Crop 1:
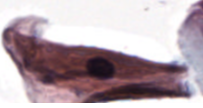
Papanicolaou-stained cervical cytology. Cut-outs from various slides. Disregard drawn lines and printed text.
Seen here: superficial squamous cell(s) (category: normal cellular component).
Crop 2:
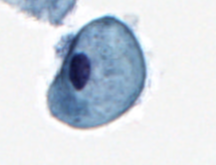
The finding here is intermediate squamous cell(s).
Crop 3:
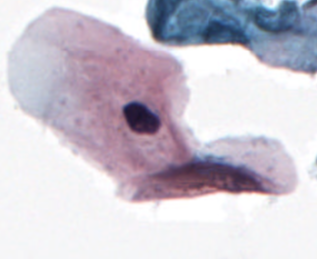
Seen here: superficial squamous cell(s) (category: normal cellular component).
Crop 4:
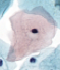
Superficial squamous cell(s).
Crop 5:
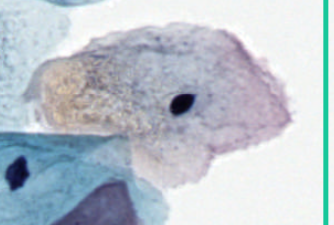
Read as superficial squamous cell(s).
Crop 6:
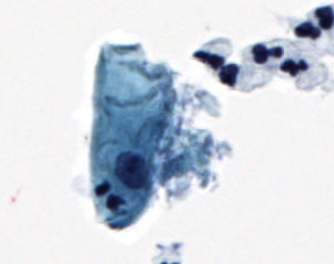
Read as intermediate squamous cell(s).
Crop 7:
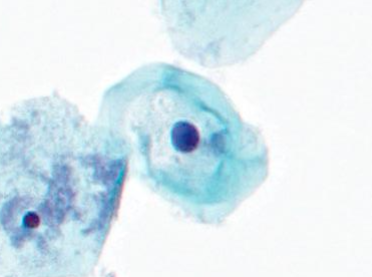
Atypical squamous cells of undetermined significance (ASC-US).
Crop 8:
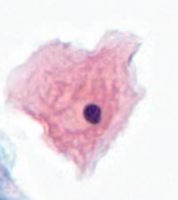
This shows superficial squamous cell(s).